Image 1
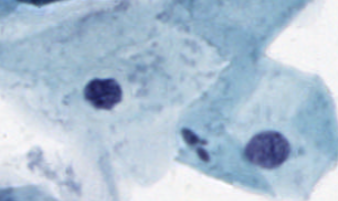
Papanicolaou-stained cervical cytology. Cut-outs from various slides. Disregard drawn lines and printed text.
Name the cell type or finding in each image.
The finding here is intermediate squamous cell(s).
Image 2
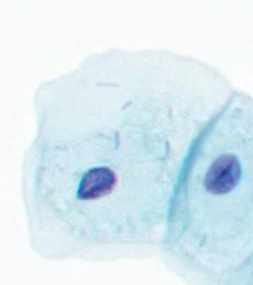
Superficial squamous cell(s). Category: normal cellular component.
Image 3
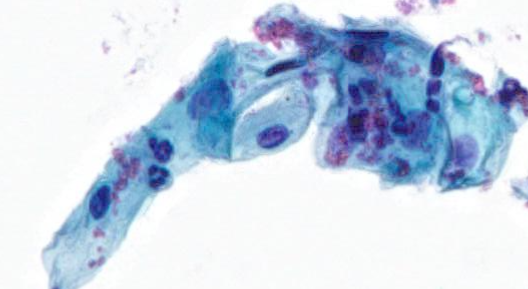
Seen here: parabasal cell(s) (category: normal cellular component).
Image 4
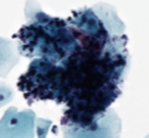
Seen here: Candida spp. (category: organism).
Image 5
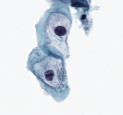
Interpretation: LSIL.